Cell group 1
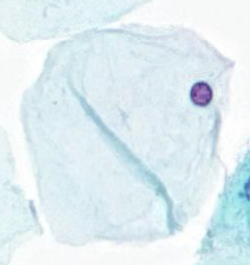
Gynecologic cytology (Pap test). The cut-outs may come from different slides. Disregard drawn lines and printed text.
Superficial squamous cell(s).
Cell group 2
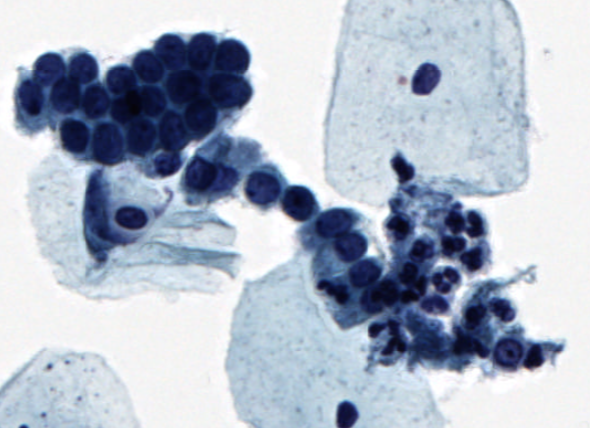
Interpretation: endocervical cell(s).
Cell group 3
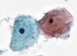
Seen here: superficial squamous cell(s) (category: normal cellular component).
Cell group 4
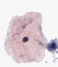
Read as superficial squamous cell(s).